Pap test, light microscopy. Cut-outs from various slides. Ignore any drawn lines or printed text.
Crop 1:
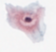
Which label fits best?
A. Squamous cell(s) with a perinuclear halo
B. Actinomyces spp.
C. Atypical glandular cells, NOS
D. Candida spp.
A. Squamous cell(s) with a perinuclear halo
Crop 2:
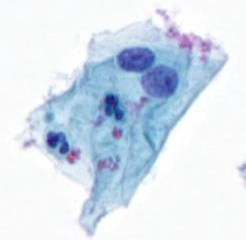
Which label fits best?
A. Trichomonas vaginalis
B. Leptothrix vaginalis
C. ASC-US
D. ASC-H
C. ASC-US